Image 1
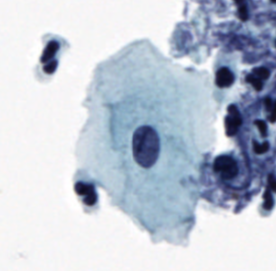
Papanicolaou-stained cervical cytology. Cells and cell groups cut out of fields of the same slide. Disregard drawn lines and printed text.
This shows intermediate squamous cell(s).
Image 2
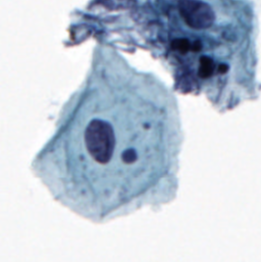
This shows intermediate squamous cell(s).
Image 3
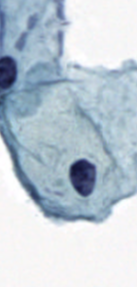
The finding here is intermediate squamous cell(s).
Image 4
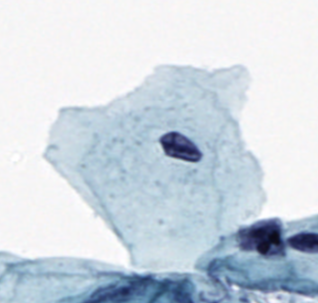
The finding here is intermediate squamous cell(s).
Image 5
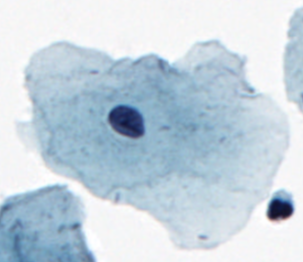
Intermediate squamous cell(s). Category: normal cellular component.
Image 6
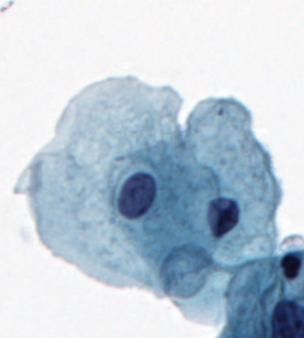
Seen here: intermediate squamous cell(s) (category: normal cellular component).